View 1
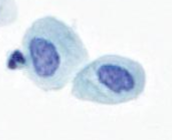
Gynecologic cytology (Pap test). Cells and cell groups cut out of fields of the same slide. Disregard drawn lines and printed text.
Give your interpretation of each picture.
Read as ASC-H.
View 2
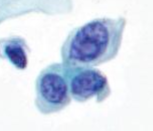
Seen here: high-grade squamous intraepithelial lesion (HSIL) (category: epithelial cell abnormality, squamous).
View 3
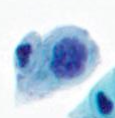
Interpretation: high-grade squamous intraepithelial lesion (HSIL).
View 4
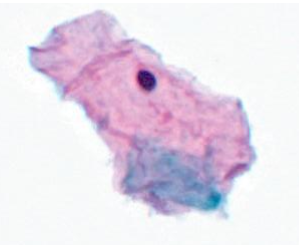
Read as superficial squamous cell(s).
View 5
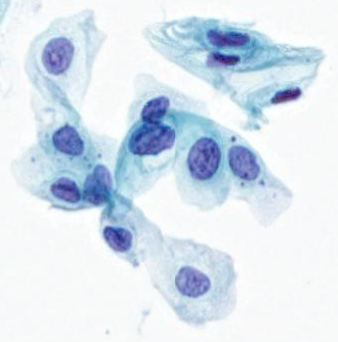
ASC-H. Category: epithelial cell abnormality, squamous.